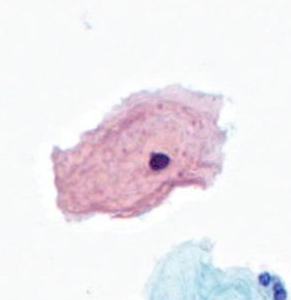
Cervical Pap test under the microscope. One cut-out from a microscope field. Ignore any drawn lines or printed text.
Superficial squamous cell(s). Category: normal cellular component.